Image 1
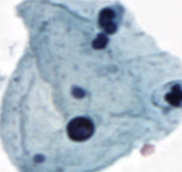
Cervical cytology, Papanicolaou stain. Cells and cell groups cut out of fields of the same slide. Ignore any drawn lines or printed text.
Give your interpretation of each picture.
Read as superficial squamous cell(s).
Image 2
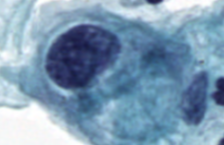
The finding here is LSIL.
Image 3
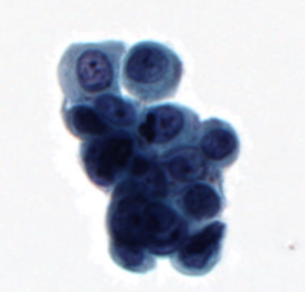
Read as high-grade squamous intraepithelial lesion (HSIL).
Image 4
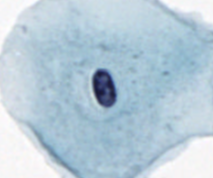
The finding here is superficial squamous cell(s).
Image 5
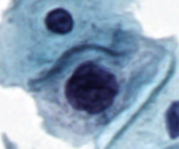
Interpretation: LSIL.